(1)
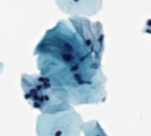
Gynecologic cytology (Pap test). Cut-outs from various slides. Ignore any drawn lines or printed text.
Interpretation: intermediate squamous cell(s).
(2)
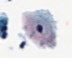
Interpretation: shift in flora suggestive of bacterial vaginosis.
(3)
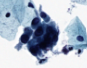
Parabasal cell(s).
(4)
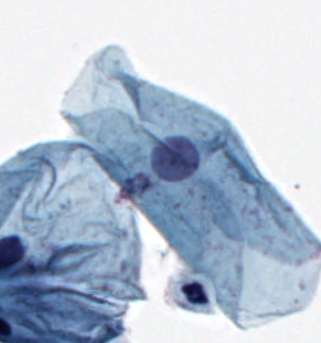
Interpretation: intermediate squamous cell(s).
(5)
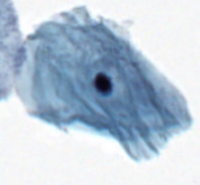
Seen here: superficial squamous cell(s) (category: normal cellular component).